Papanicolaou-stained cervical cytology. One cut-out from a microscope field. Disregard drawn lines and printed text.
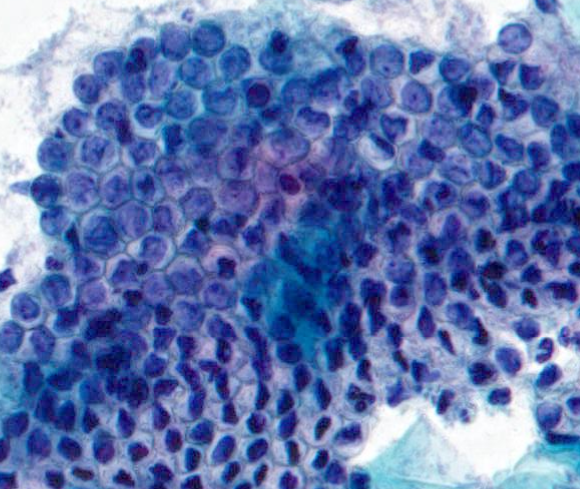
Interpretation: endocervical glandular cell(s).